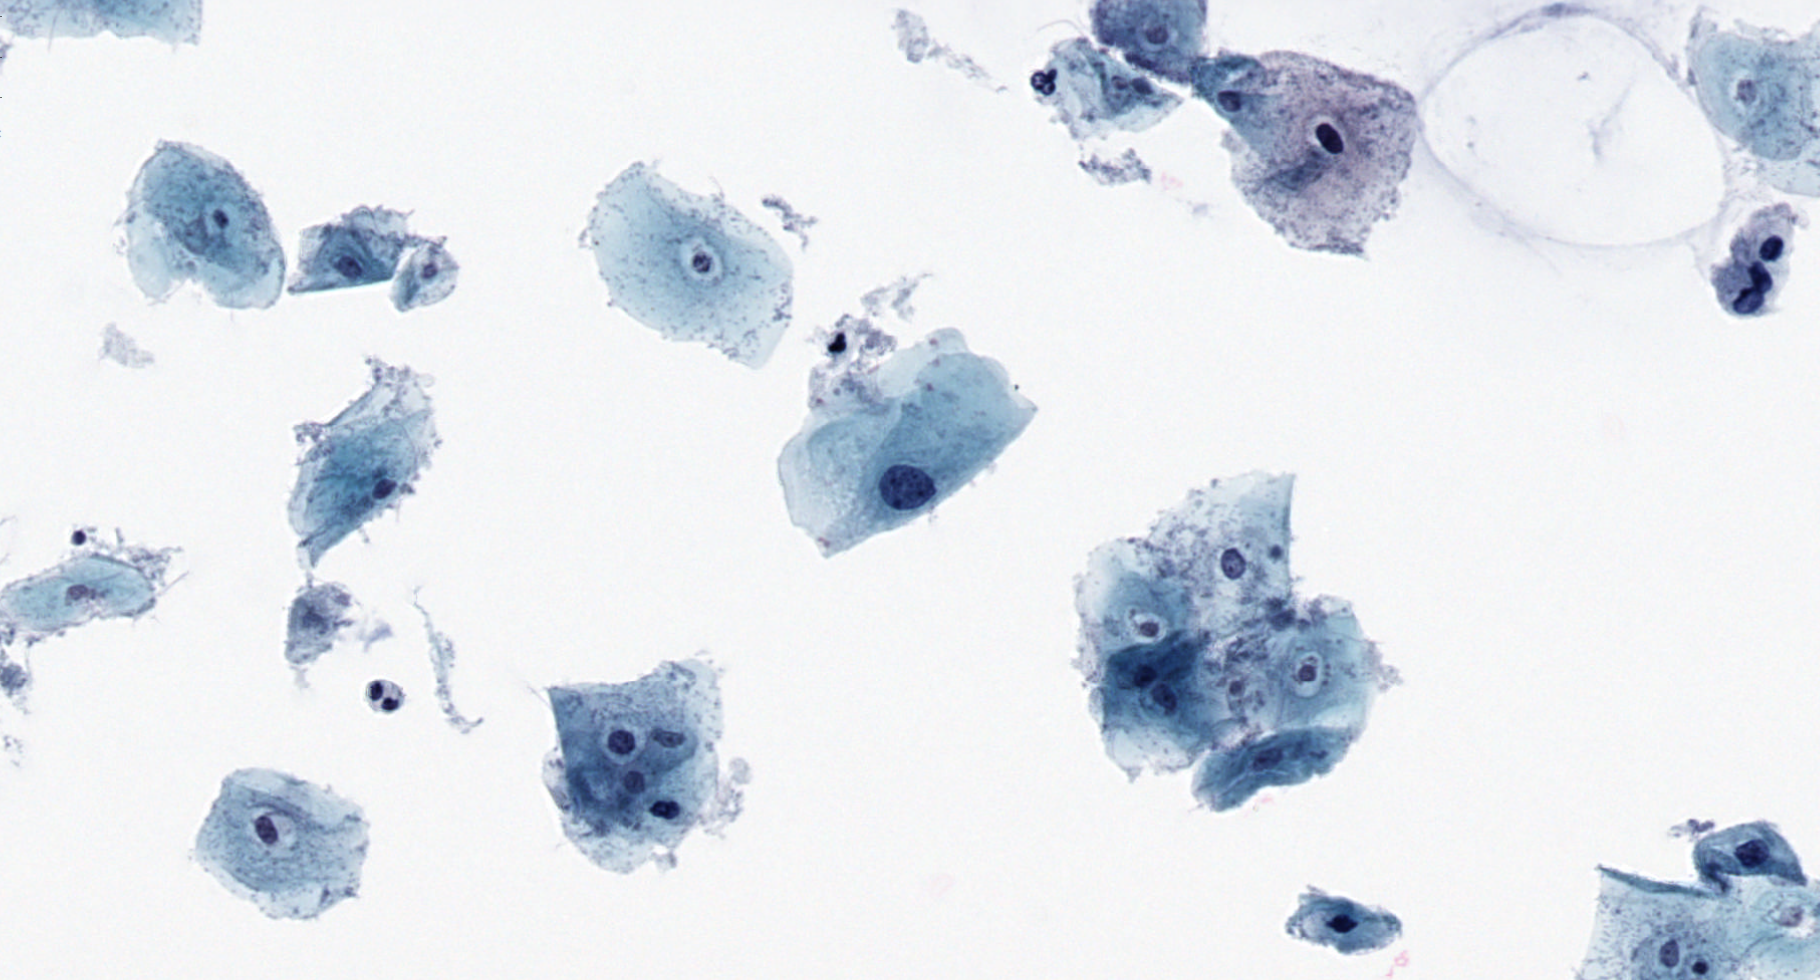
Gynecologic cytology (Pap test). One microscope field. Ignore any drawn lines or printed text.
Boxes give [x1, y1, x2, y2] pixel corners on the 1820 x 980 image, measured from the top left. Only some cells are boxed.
- [137, 727, 427, 956]: squamous cell(s) with a perinuclear halo
- [517, 104, 887, 415]: squamous cell(s) with a perinuclear halo
- [1147, 2, 1511, 324]: squamous cell(s) with a perinuclear halo